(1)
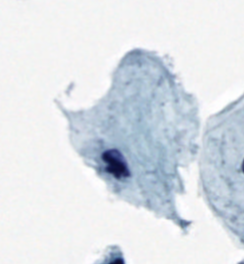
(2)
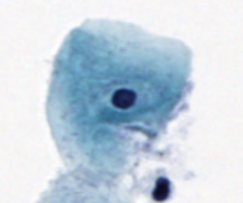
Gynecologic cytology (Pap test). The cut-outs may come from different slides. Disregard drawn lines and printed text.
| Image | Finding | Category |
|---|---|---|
| 1 | superficial squamous cell(s) | normal cellular component |
| 2 | superficial squamous cell(s) | normal cellular component |